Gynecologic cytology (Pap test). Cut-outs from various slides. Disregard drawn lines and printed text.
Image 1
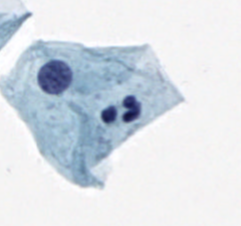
{"finding": "intermediate squamous cell(s)", "category": "normal cellular component"}
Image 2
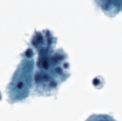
{"finding": "Trichomonas vaginalis", "category": "organism"}
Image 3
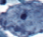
{"finding": "Gardnerella vaginalis", "category": "organism"}
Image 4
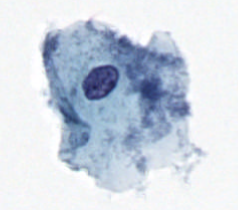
{"finding": "intermediate squamous cell(s)", "category": "normal cellular component"}
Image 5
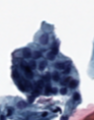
{"finding": "endocervical cell(s)", "category": "normal cellular component"}